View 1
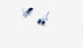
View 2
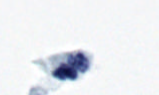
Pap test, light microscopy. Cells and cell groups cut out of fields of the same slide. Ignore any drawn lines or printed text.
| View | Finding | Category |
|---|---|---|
| 1 | polymorphonuclear neutrophil(s) | - |
| 2 | polymorphonuclear neutrophil(s) | - |